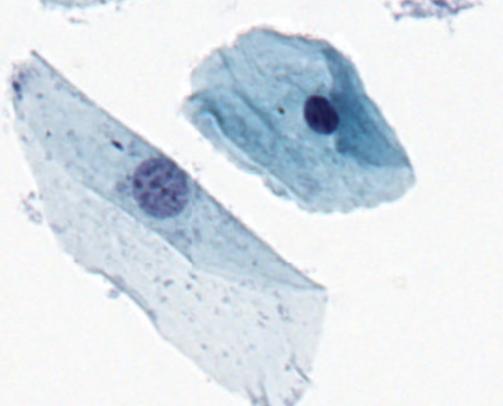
Pap test, light microscopy.
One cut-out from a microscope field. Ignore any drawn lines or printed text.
Seen here: intermediate squamous cell(s) (category: normal cellular component).